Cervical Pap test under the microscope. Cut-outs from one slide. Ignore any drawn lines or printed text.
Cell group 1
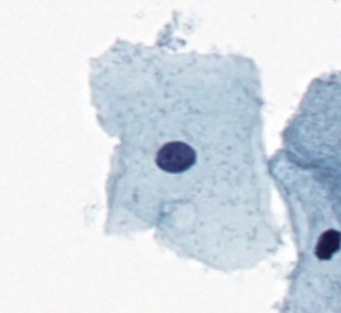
Interpretation: intermediate squamous cell(s).
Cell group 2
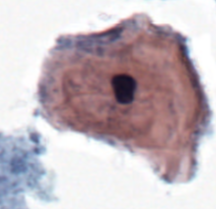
Seen here: superficial squamous cell(s) (category: normal cellular component).
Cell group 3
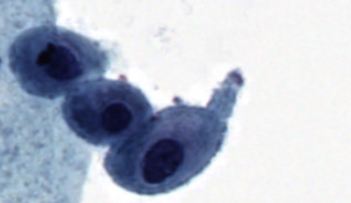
Squamous metaplasia. Category: non-neoplastic finding.
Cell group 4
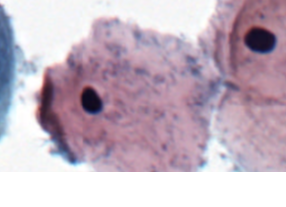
This shows superficial squamous cell(s).